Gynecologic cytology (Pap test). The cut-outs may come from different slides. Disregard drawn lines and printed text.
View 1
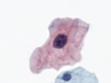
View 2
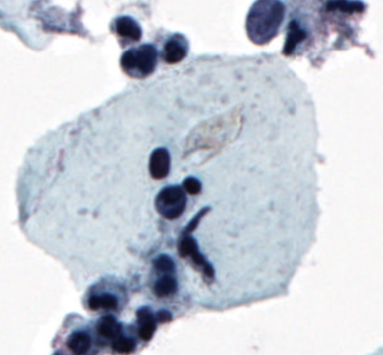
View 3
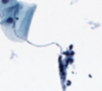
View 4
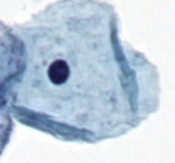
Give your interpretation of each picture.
View 1: low-grade squamous intraepithelial lesion (LSIL)
View 2: superficial squamous cell(s)
View 3: Candida spp.
View 4: superficial squamous cell(s)